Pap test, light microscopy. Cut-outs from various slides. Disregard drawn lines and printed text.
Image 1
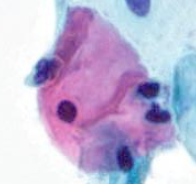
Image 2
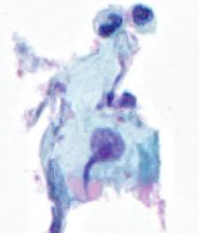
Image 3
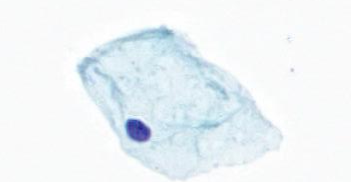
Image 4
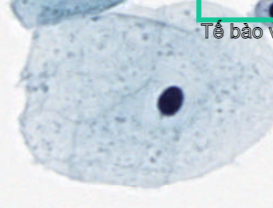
Image 1: superficial squamous cell(s)
Image 2: intermediate squamous cell(s)
Image 3: superficial squamous cell(s)
Image 4: intermediate squamous cell(s)